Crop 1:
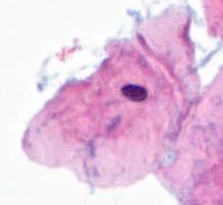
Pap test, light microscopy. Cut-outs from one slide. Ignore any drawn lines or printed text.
Interpretation: superficial squamous cell(s).
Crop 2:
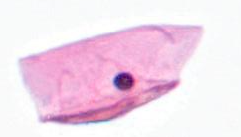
Read as superficial squamous cell(s).
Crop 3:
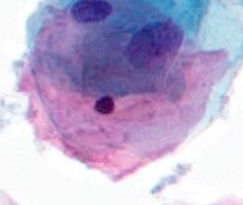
The finding here is LSIL.
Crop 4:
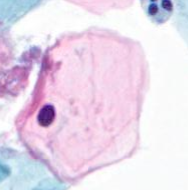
The finding here is superficial squamous cell(s).
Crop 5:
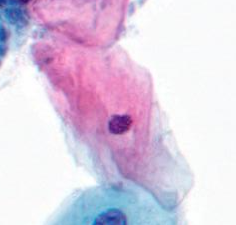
Read as superficial squamous cell(s).
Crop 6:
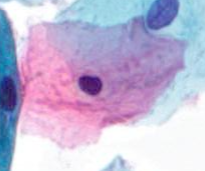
This shows ASC-US.